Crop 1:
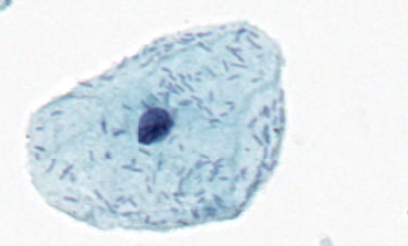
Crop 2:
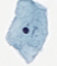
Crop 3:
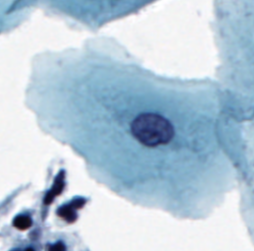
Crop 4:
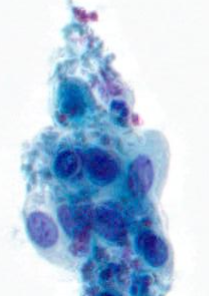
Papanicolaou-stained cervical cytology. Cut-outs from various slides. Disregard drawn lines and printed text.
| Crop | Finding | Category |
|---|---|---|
| 1 | intermediate squamous cell(s) | normal cellular component |
| 2 | superficial squamous cell(s) | normal cellular component |
| 3 | intermediate squamous cell(s) | normal cellular component |
| 4 | ASC-H | epithelial cell abnormality, squamous |